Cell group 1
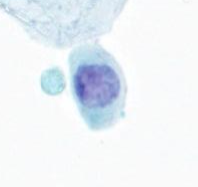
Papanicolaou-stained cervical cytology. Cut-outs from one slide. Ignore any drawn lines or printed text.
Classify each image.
Seen here: atypical squamous cells, cannot exclude HSIL (ASC-H) (category: epithelial cell abnormality, squamous).
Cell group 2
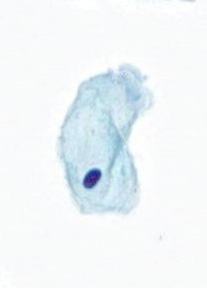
Interpretation: superficial squamous cell(s).
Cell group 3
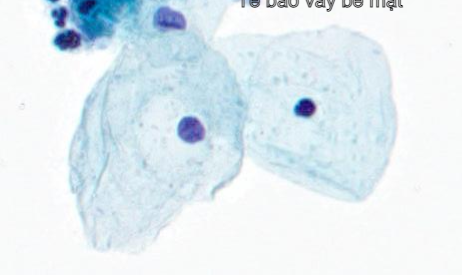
Interpretation: superficial squamous cell(s).
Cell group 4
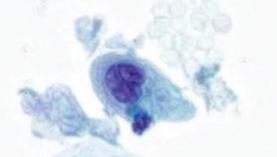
Atypical squamous cells, cannot exclude HSIL (ASC-H).
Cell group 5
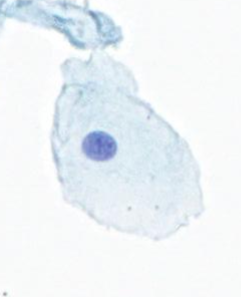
Intermediate squamous cell(s).